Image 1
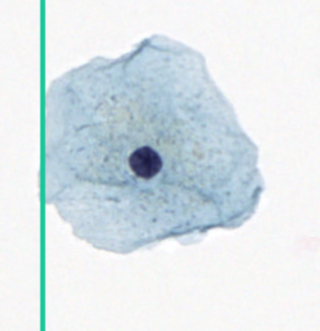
Cervical Pap test under the microscope.
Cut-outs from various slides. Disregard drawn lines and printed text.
Finding: intermediate squamous cell(s)
Category: normal cellular component
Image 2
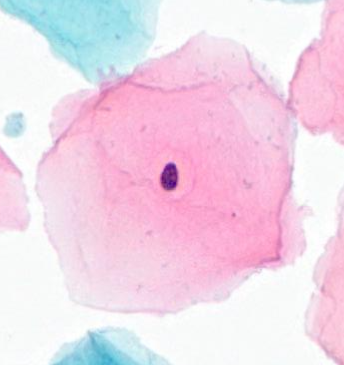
Finding: superficial squamous cell(s)
Category: normal cellular component
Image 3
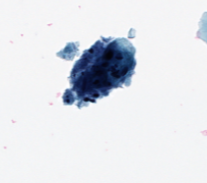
Finding: ASC-H
Category: epithelial cell abnormality, squamous